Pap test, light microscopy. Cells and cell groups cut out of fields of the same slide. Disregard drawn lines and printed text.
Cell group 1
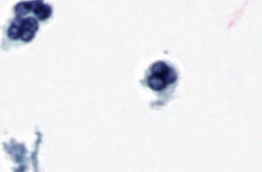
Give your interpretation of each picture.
The finding here is neutrophil(s).
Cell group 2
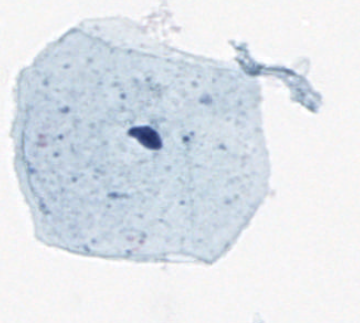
This shows superficial squamous cell(s).
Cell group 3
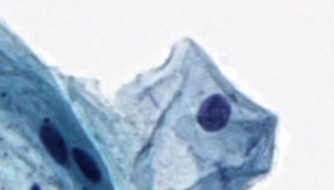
Read as intermediate squamous cell(s).
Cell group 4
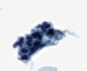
The finding here is neutrophil(s).